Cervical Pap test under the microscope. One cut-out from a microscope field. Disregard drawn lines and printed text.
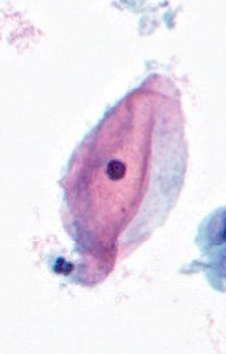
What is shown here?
Read as superficial squamous cell(s).